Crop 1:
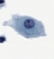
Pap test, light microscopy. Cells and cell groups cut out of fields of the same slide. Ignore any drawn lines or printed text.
{"finding": "squamous metaplasia", "category": "non-neoplastic finding"}
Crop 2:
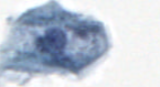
{"finding": "intermediate squamous cell(s)", "category": "normal cellular component"}
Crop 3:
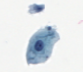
{"finding": "squamous metaplasia", "category": "non-neoplastic finding"}
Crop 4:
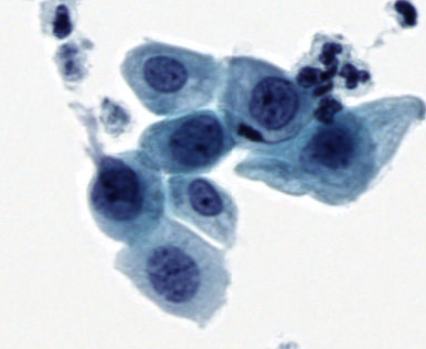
{"finding": "squamous metaplasia", "category": "non-neoplastic finding"}
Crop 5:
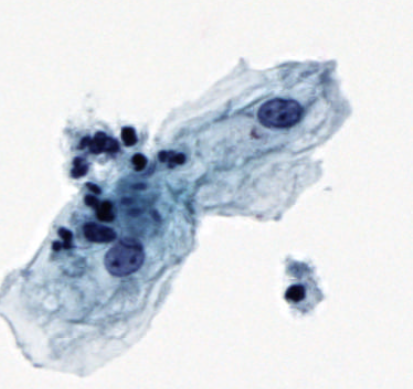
{"finding": "intermediate squamous cell(s)", "category": "normal cellular component"}
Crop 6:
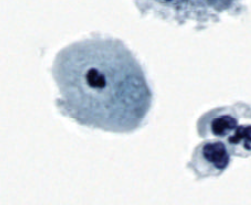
{"finding": "squamous metaplasia", "category": "non-neoplastic finding"}